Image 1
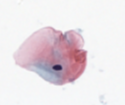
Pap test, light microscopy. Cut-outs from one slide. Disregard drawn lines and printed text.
Finding: superficial squamous cell(s)
Category: normal cellular component
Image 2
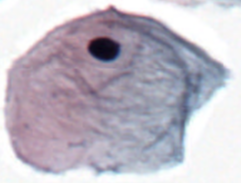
Finding: superficial squamous cell(s)
Category: normal cellular component
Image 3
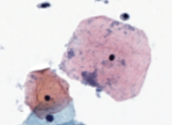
Finding: superficial squamous cell(s)
Category: normal cellular component
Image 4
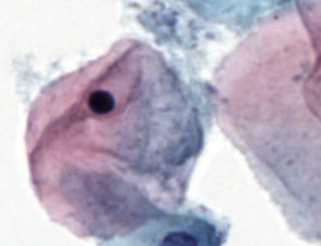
Finding: superficial squamous cell(s)
Category: normal cellular component
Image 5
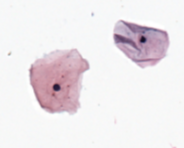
Finding: superficial squamous cell(s)
Category: normal cellular component